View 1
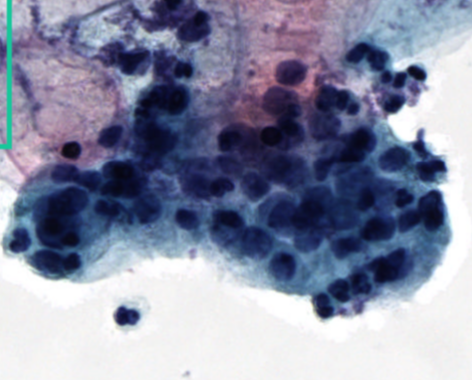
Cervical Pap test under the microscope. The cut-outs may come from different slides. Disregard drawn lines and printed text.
Seen here: endocervical glandular cell(s) (category: normal cellular component).
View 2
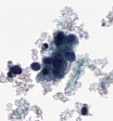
High-grade squamous intraepithelial lesion (HSIL). Category: epithelial cell abnormality, squamous.
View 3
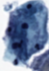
Shift in flora suggestive of bacterial vaginosis.
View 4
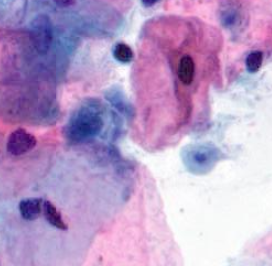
Interpretation: Trichomonas vaginalis.